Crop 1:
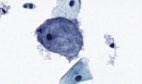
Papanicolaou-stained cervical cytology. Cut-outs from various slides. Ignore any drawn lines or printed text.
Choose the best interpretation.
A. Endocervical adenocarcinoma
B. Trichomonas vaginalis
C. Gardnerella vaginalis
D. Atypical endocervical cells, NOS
C. Gardnerella vaginalis
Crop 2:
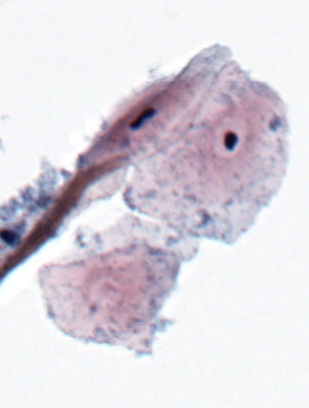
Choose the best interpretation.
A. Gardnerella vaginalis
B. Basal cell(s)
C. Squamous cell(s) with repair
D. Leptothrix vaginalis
C. Squamous cell(s) with repair
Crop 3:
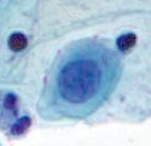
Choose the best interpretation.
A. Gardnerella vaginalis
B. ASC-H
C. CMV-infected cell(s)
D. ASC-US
B. ASC-H